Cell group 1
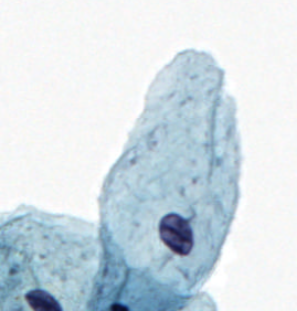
Pap test, light microscopy.
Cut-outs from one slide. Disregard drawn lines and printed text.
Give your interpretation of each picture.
This shows intermediate squamous cell(s).
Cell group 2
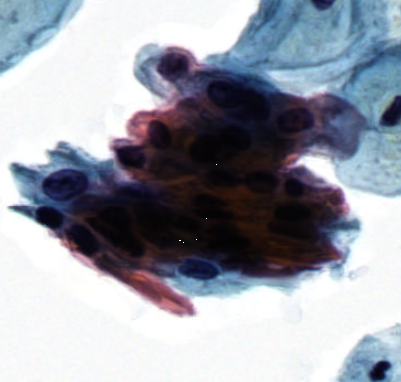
Interpretation: ASC-H.
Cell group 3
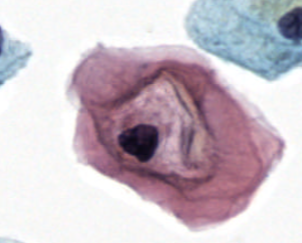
Seen here: ASC-US (category: epithelial cell abnormality, squamous).
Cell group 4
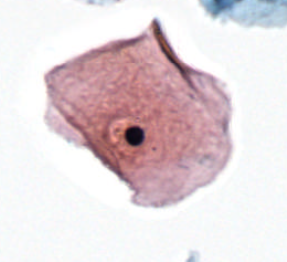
Seen here: superficial squamous cell(s) (category: normal cellular component).
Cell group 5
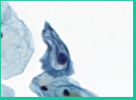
Interpretation: ASC-US.